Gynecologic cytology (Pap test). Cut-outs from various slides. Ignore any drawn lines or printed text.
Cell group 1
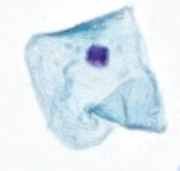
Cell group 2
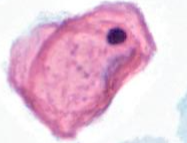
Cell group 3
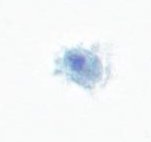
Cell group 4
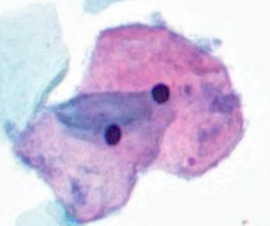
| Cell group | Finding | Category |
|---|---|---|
| 1 | intermediate squamous cell(s) | normal cellular component |
| 2 | superficial squamous cell(s) | normal cellular component |
| 3 | Trichomonas vaginalis | organism |
| 4 | superficial squamous cell(s) | normal cellular component |